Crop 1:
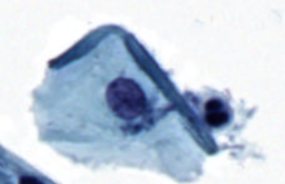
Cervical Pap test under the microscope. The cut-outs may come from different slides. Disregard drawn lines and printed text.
This shows intermediate squamous cell(s).
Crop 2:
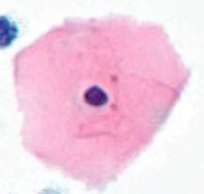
Seen here: superficial squamous cell(s) (category: normal cellular component).
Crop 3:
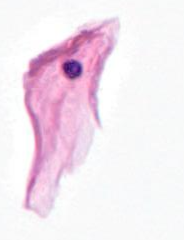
Superficial squamous cell(s). Category: normal cellular component.
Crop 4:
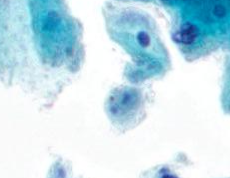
Interpretation: Trichomonas vaginalis.
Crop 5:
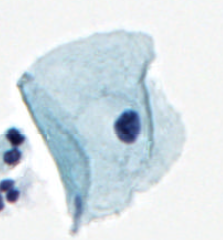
This shows intermediate squamous cell(s).